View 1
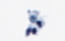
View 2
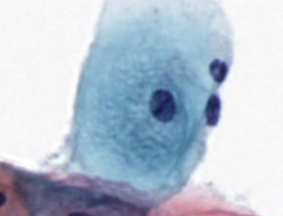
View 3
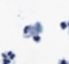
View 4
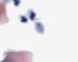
Papanicolaou-stained cervical cytology.
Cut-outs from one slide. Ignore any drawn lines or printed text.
View 1: Trichomonas vaginalis
View 2: intermediate squamous cell(s)
View 3: Trichomonas vaginalis
View 4: Trichomonas vaginalis